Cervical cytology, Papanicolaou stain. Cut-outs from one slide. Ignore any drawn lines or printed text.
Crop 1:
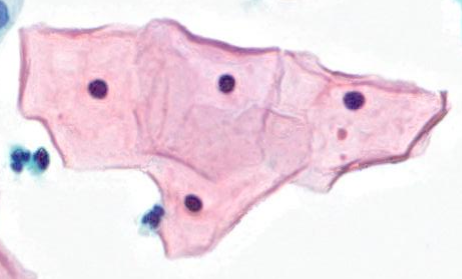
Finding: superficial squamous cell(s)
Category: normal cellular component
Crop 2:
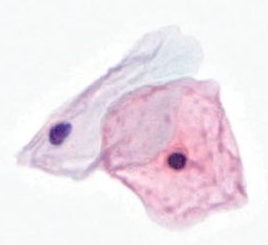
Finding: superficial squamous cell(s)
Category: normal cellular component
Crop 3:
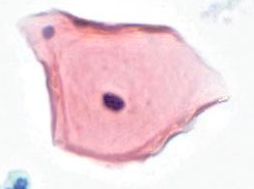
Finding: superficial squamous cell(s)
Category: normal cellular component
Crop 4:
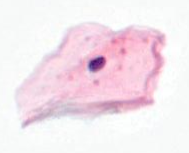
Finding: superficial squamous cell(s)
Category: normal cellular component
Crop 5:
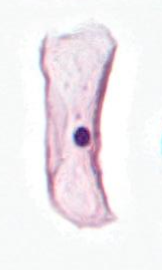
Finding: superficial squamous cell(s)
Category: normal cellular component
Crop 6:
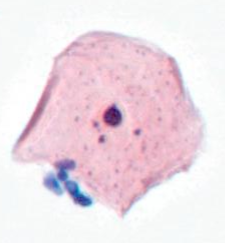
Finding: superficial squamous cell(s)
Category: normal cellular component